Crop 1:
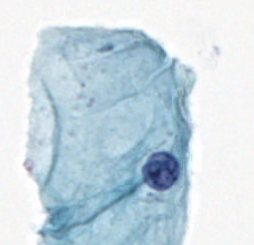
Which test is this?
Cervical cytology, Papanicolaou stain.
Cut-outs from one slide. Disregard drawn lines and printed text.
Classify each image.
Read as intermediate squamous cell(s).
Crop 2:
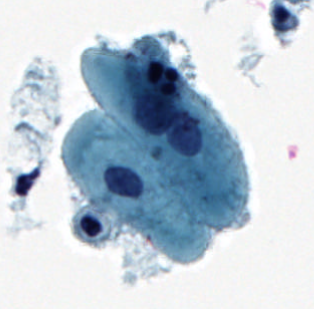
The finding here is parabasal cell(s).
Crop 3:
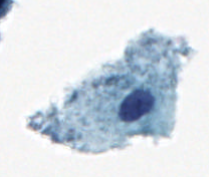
This shows intermediate squamous cell(s).
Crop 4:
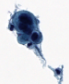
The finding here is high-grade squamous intraepithelial lesion (HSIL).
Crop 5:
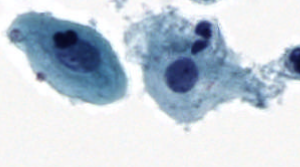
Squamous metaplasia. Category: non-neoplastic finding.